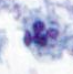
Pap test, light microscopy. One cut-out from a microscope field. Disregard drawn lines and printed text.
Interpretation: neutrophil(s).